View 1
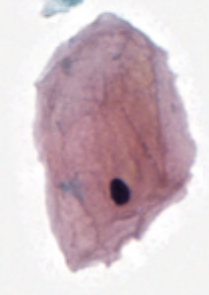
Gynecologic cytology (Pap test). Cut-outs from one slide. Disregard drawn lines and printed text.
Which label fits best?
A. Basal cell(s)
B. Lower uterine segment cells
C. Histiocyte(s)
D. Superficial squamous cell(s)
D. Superficial squamous cell(s)
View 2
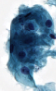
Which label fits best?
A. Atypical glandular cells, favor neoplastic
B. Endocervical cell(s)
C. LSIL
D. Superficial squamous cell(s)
C. LSIL
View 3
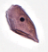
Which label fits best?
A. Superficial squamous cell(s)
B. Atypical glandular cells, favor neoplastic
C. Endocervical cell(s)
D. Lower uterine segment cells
A. Superficial squamous cell(s)